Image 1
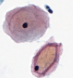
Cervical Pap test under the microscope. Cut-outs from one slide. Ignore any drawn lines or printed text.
Superficial squamous cell(s). Category: normal cellular component.
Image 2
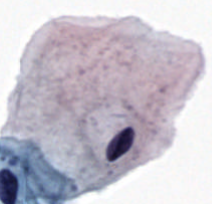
Read as superficial squamous cell(s).
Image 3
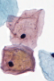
Superficial squamous cell(s). Category: normal cellular component.
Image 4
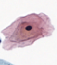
Interpretation: superficial squamous cell(s).
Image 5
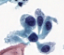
HSIL.